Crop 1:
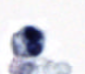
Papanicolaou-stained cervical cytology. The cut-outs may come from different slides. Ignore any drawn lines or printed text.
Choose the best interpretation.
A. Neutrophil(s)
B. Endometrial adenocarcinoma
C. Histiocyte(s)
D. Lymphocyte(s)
A. Neutrophil(s)
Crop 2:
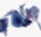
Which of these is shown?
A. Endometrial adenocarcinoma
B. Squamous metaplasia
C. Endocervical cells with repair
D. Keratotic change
B. Squamous metaplasia